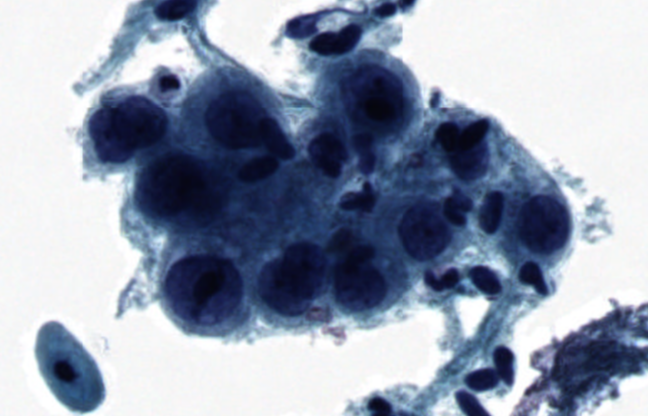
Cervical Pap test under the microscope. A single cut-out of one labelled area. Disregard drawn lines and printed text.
Atypical endocervical cells, favor neoplastic.